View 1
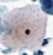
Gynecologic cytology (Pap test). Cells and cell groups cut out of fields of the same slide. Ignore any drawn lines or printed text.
{"finding": "superficial squamous cell(s)", "category": "normal cellular component"}
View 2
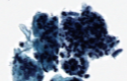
{"finding": "neutrophil(s)"}
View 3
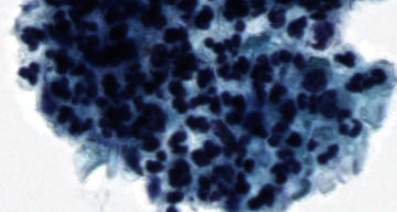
{"finding": "neutrophil(s)"}
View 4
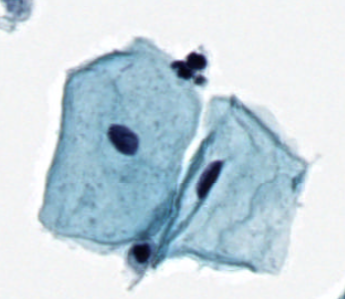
{"finding": "intermediate squamous cell(s)", "category": "normal cellular component"}
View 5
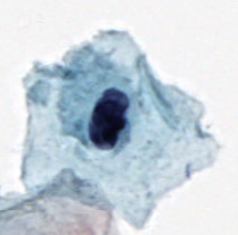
{"finding": "intermediate squamous cell(s)", "category": "normal cellular component"}